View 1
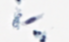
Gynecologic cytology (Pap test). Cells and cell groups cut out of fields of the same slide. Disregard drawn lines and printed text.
Interpretation: endocervical glandular cell(s).
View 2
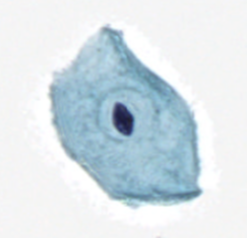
Superficial squamous cell(s).
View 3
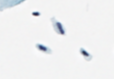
Endocervical glandular cell(s).